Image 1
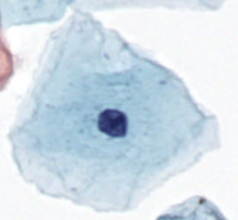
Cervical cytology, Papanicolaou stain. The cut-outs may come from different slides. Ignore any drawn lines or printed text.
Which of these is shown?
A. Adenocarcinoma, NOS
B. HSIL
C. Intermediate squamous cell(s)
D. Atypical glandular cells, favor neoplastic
C. Intermediate squamous cell(s)
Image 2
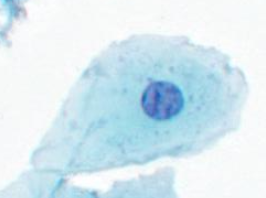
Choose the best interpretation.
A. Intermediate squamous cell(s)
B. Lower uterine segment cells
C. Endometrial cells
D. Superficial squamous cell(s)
A. Intermediate squamous cell(s)
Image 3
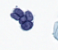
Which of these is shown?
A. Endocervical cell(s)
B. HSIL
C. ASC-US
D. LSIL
B. HSIL